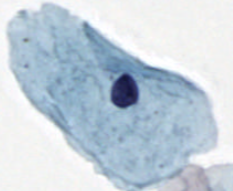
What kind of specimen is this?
Papanicolaou-stained cervical cytology.
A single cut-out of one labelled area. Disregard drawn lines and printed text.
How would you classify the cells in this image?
This shows intermediate squamous cell(s).